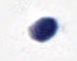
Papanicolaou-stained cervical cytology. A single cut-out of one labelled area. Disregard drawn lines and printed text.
Read as lymphocyte(s).